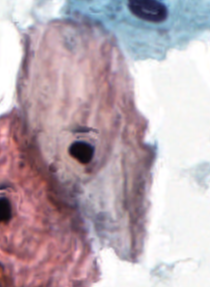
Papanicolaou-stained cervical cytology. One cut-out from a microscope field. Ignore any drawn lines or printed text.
Finding: superficial squamous cell(s)
Category: normal cellular component